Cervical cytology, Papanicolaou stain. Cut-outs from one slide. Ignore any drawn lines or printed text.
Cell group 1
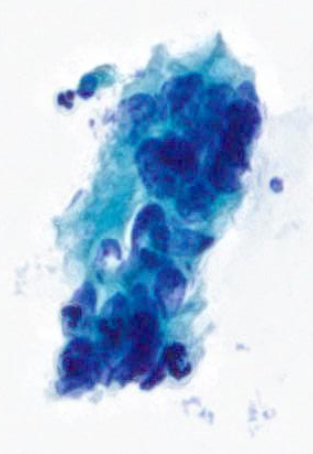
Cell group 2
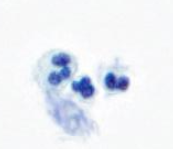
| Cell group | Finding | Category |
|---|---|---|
| 1 | adenocarcinoma in situ | epithelial cell abnormality, glandular |
| 2 | neutrophil(s) | - |